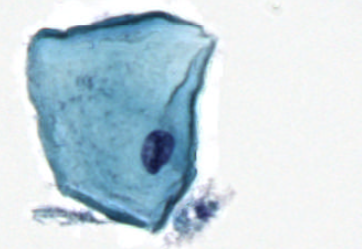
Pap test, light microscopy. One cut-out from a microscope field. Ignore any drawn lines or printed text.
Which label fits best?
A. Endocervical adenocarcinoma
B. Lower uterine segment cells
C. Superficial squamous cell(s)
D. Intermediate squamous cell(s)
D. Intermediate squamous cell(s)